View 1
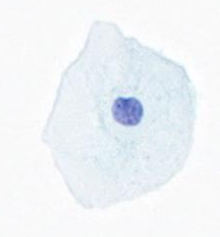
Papanicolaou-stained cervical cytology.
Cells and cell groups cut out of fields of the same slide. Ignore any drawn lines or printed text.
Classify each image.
Read as intermediate squamous cell(s).
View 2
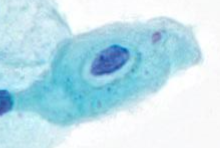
Read as squamous cell(s) with a perinuclear halo.
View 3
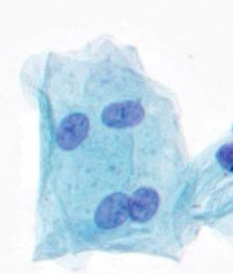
Intermediate squamous cell(s). Category: normal cellular component.
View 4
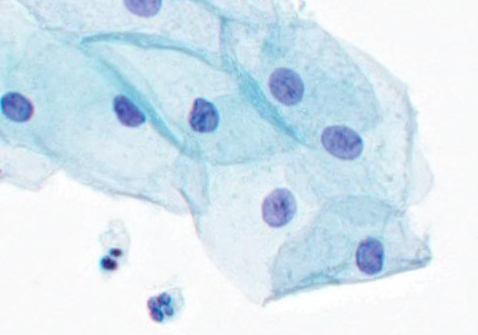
Read as intermediate squamous cell(s).
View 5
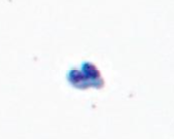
The finding here is neutrophil(s).
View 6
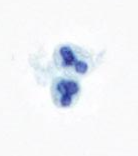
The finding here is neutrophil(s).